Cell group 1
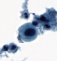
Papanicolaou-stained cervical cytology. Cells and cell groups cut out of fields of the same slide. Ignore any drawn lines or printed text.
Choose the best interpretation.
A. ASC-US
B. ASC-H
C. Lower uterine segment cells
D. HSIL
B. ASC-H
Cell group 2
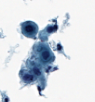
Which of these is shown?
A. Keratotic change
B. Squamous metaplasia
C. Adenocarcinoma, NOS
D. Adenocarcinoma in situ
B. Squamous metaplasia